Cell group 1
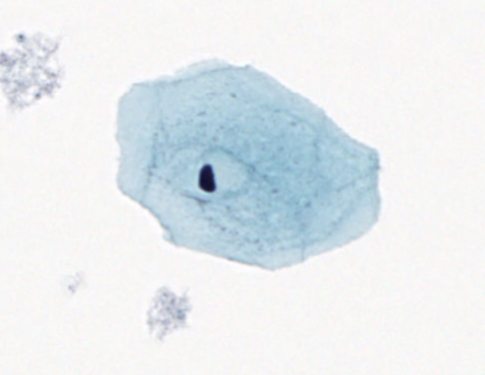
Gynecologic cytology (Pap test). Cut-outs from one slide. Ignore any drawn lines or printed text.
Superficial squamous cell(s). Category: normal cellular component.
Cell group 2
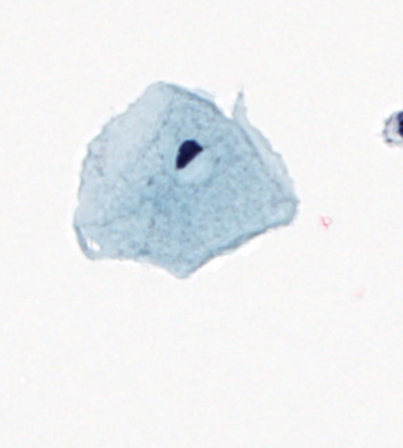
Superficial squamous cell(s). Category: normal cellular component.
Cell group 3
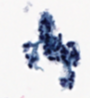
This shows neutrophil(s).
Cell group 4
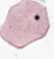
Seen here: superficial squamous cell(s) (category: normal cellular component).
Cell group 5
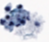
The finding here is neutrophil(s).
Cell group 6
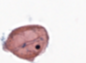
Read as superficial squamous cell(s).
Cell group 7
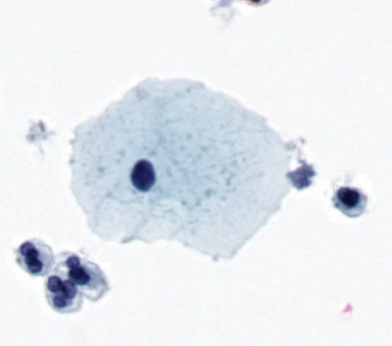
Read as superficial squamous cell(s).
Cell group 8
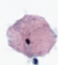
Read as superficial squamous cell(s).